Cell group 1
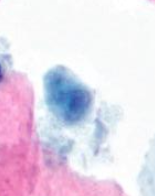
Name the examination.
Cervical Pap test under the microscope.
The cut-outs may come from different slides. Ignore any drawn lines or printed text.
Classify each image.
Interpretation: Trichomonas vaginalis.
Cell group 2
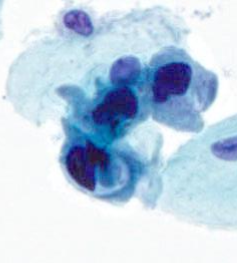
This shows HSIL.